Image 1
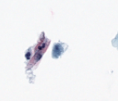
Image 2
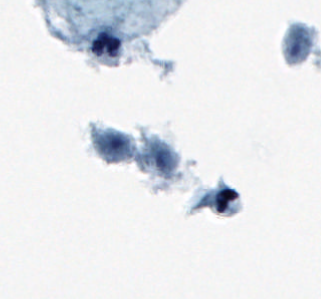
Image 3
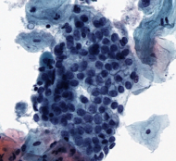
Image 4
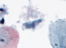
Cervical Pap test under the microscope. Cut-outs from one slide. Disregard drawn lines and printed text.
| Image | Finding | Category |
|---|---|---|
| 1 | Trichomonas vaginalis | organism |
| 2 | Trichomonas vaginalis | organism |
| 3 | endocervical glandular cell(s) | normal cellular component |
| 4 | Trichomonas vaginalis | organism |